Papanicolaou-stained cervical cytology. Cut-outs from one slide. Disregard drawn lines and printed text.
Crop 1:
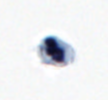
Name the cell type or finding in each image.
Interpretation: polymorphonuclear neutrophil(s).
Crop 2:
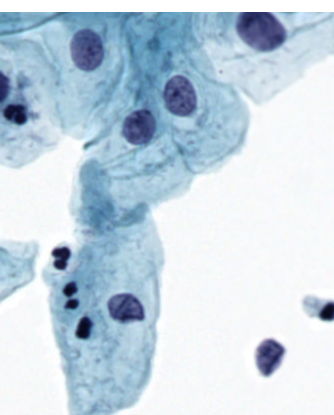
The finding here is intermediate squamous cell(s).
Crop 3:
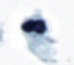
This shows polymorphonuclear neutrophil(s).
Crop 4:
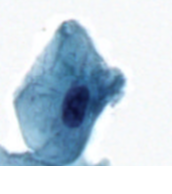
Interpretation: intermediate squamous cell(s).
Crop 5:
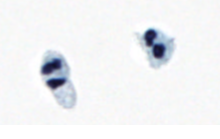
This shows polymorphonuclear neutrophil(s).